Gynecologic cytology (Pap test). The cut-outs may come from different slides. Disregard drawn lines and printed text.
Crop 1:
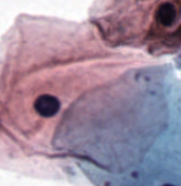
This shows superficial squamous cell(s).
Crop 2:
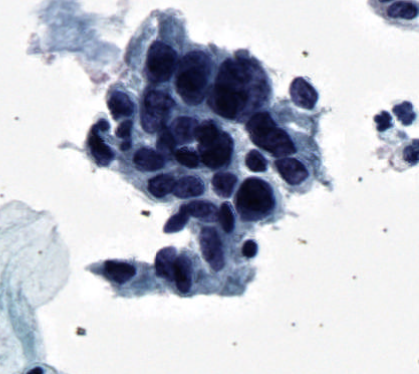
The finding here is adenocarcinoma, NOS.
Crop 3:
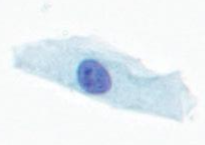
This shows intermediate squamous cell(s).
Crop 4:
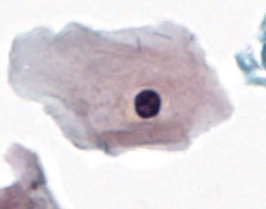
The finding here is superficial squamous cell(s).
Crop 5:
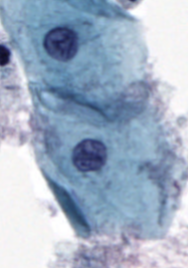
Interpretation: intermediate squamous cell(s).
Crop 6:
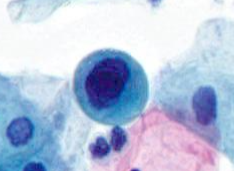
Read as ASC-H.